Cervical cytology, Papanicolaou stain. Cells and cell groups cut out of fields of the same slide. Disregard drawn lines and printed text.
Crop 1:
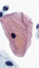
Finding: superficial squamous cell(s)
Category: normal cellular component
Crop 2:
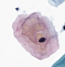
Finding: superficial squamous cell(s)
Category: normal cellular component
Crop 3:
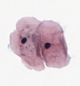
Finding: superficial squamous cell(s)
Category: normal cellular component
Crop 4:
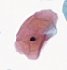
Finding: superficial squamous cell(s)
Category: normal cellular component
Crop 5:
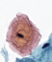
Finding: superficial squamous cell(s)
Category: normal cellular component